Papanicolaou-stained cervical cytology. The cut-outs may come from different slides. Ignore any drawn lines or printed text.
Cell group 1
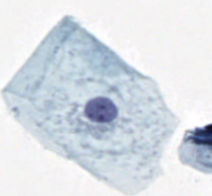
Read as intermediate squamous cell(s).
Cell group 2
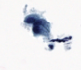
Seen here: atypical squamous cells, cannot exclude HSIL (ASC-H) (category: epithelial cell abnormality, squamous).